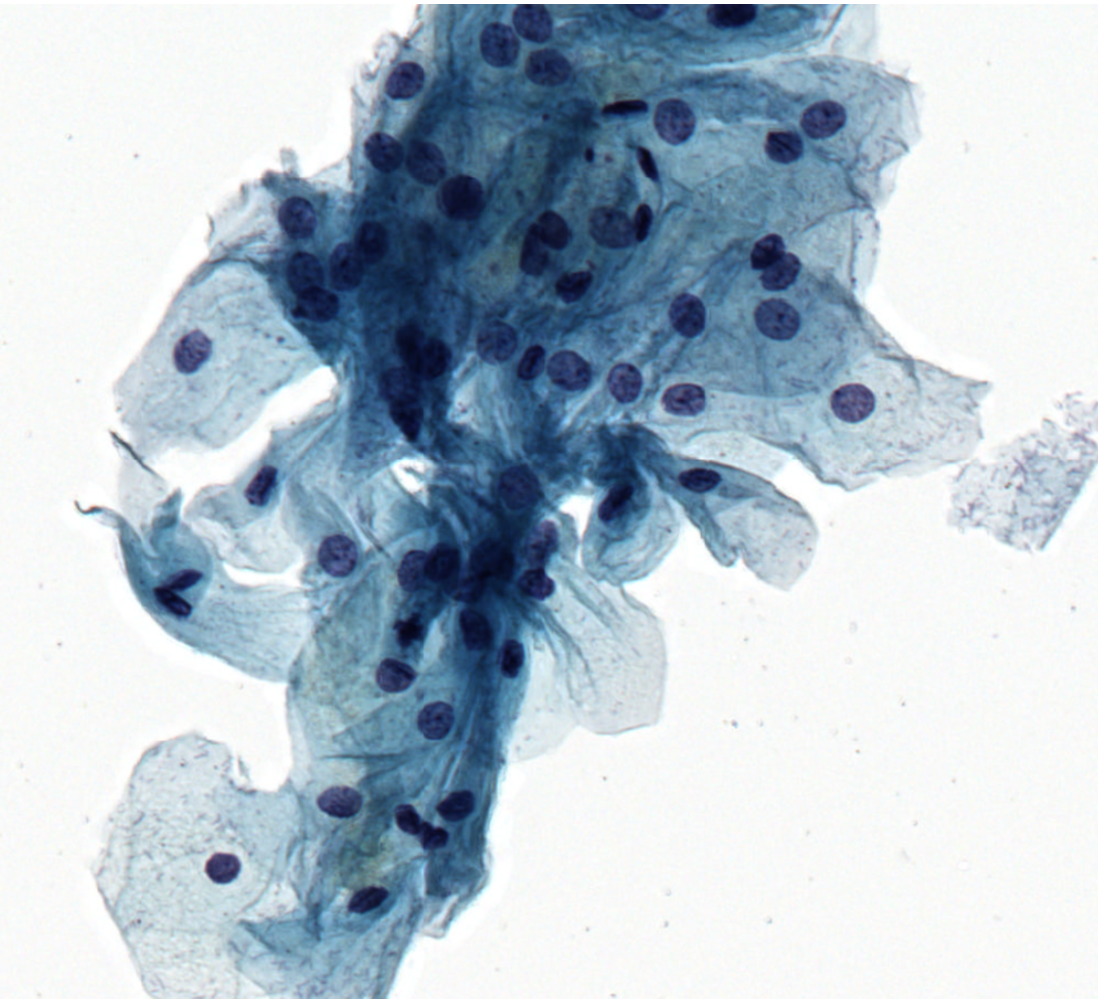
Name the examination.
Pap test, light microscopy.
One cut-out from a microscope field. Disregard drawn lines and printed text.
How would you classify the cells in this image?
Interpretation: intermediate squamous cell(s).